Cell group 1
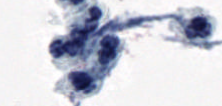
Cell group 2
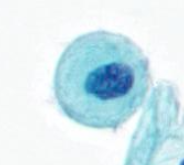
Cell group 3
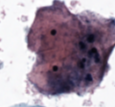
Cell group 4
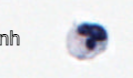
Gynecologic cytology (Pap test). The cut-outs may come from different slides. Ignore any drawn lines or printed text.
{"cell_group_1": "neutrophil(s)", "cell_group_2": "squamous metaplasia", "cell_group_3": "Gardnerella vaginalis", "cell_group_4": "neutrophil(s)"}